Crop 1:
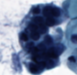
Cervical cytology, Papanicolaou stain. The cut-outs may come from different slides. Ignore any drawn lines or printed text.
Read as endocervical cell(s).
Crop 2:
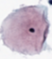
Read as superficial squamous cell(s).
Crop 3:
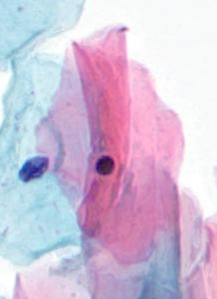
Read as superficial squamous cell(s).
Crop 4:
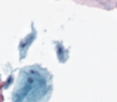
Seen here: Trichomonas vaginalis (category: organism).